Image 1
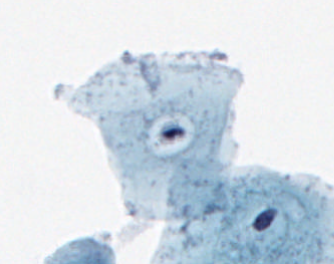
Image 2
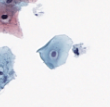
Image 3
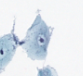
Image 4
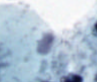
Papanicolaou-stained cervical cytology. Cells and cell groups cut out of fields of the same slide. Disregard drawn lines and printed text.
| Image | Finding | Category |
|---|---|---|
| 1 | squamous cell(s) with a perinuclear halo | - |
| 2 | squamous cell(s) with a perinuclear halo | - |
| 3 | squamous cell(s) with a perinuclear halo | - |
| 4 | Trichomonas vaginalis | organism |